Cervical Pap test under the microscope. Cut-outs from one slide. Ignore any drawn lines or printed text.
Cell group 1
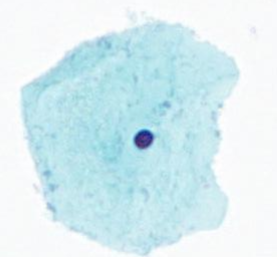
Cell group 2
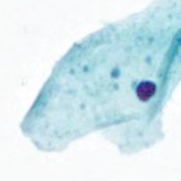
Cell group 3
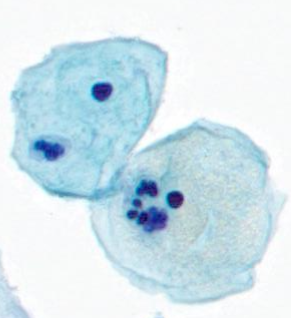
Cell group 1: superficial squamous cell(s)
Cell group 2: superficial squamous cell(s)
Cell group 3: superficial squamous cell(s)